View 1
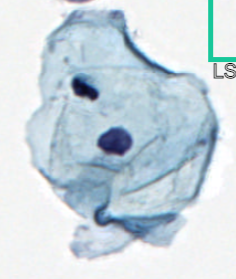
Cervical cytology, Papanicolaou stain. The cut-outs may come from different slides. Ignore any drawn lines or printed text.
{"finding": "intermediate squamous cell(s)", "category": "normal cellular component"}
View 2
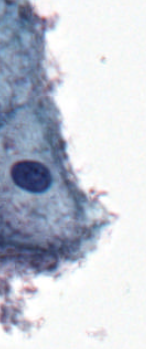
{"finding": "intermediate squamous cell(s)", "category": "normal cellular component"}
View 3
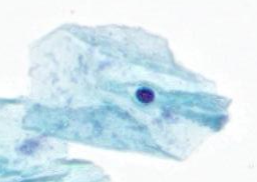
{"finding": "intermediate squamous cell(s)", "category": "normal cellular component"}
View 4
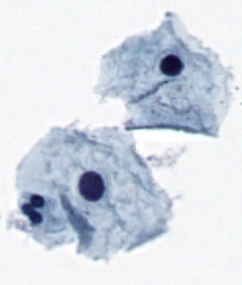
{"finding": "intermediate squamous cell(s)", "category": "normal cellular component"}